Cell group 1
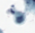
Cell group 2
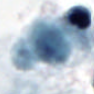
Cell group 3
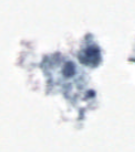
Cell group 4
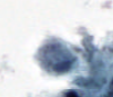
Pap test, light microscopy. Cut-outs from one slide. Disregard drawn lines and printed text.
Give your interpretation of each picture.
Cell group 1: Trichomonas vaginalis
Cell group 2: Trichomonas vaginalis
Cell group 3: Trichomonas vaginalis
Cell group 4: Trichomonas vaginalis